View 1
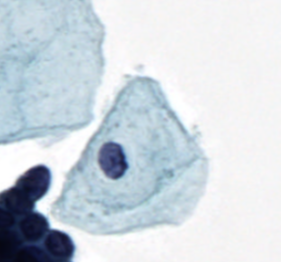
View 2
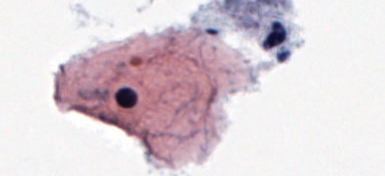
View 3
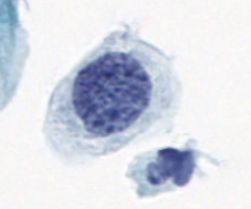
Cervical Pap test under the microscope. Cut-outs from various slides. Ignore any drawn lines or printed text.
View 1: intermediate squamous cell(s)
View 2: superficial squamous cell(s)
View 3: atypical squamous cells, cannot exclude HSIL (ASC-H)